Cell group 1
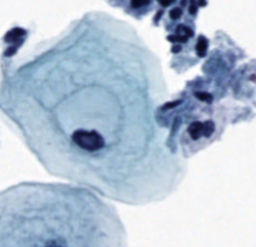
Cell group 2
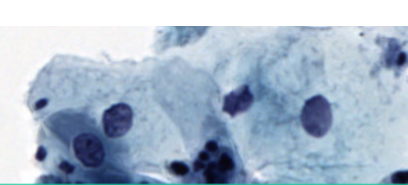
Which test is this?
Papanicolaou-stained cervical cytology.
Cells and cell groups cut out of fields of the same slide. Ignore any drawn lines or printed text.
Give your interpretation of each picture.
Cell group 1: intermediate squamous cell(s)
Cell group 2: intermediate squamous cell(s)